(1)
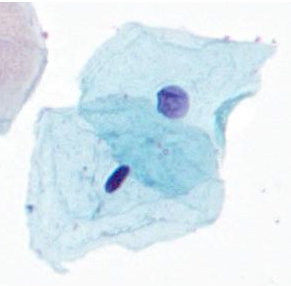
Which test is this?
Cervical cytology, Papanicolaou stain.
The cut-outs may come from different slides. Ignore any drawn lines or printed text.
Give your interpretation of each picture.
The finding here is intermediate squamous cell(s).
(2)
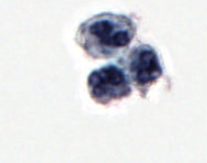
Read as polymorphonuclear neutrophil(s).
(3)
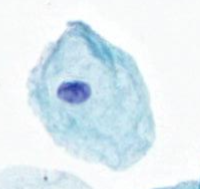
Read as intermediate squamous cell(s).
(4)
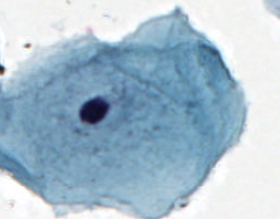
Read as intermediate squamous cell(s).
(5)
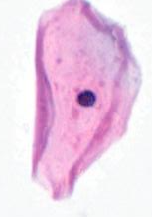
Interpretation: superficial squamous cell(s).